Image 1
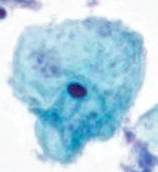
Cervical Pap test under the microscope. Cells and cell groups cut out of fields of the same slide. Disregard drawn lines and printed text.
Finding: Gardnerella vaginalis (shift in flora suggestive of bacterial vaginosis)
Category: organism
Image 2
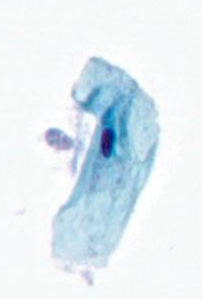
Finding: superficial squamous cell(s)
Category: normal cellular component
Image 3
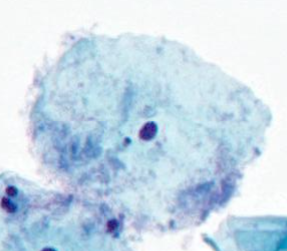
Finding: superficial squamous cell(s)
Category: normal cellular component
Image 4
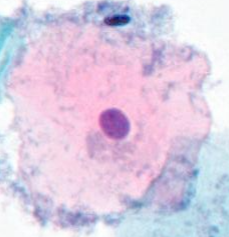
Finding: superficial squamous cell(s)
Category: normal cellular component
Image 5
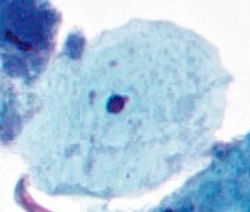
Finding: superficial squamous cell(s)
Category: normal cellular component
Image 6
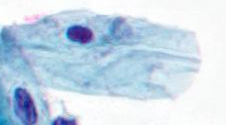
Finding: intermediate squamous cell(s)
Category: normal cellular component
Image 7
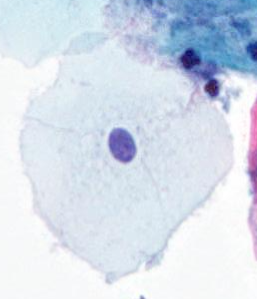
Finding: intermediate squamous cell(s)
Category: normal cellular component
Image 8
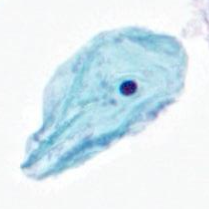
Finding: superficial squamous cell(s)
Category: normal cellular component